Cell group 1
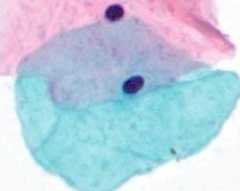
Cervical Pap test under the microscope.
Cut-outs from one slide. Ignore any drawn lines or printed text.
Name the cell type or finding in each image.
Superficial squamous cell(s). Category: normal cellular component.
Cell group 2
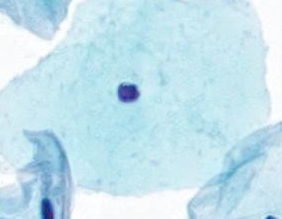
The finding here is superficial squamous cell(s).
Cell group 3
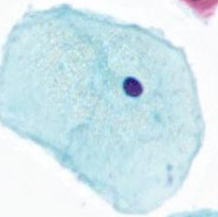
Interpretation: superficial squamous cell(s).